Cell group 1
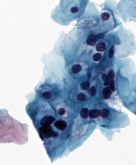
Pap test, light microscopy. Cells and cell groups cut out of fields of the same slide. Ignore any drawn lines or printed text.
LSIL.
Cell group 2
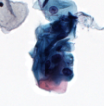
LSIL. Category: epithelial cell abnormality, squamous.
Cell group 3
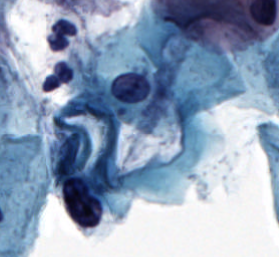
LSIL.
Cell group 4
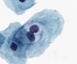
The finding here is LSIL.
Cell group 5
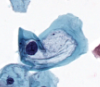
Seen here: LSIL (category: epithelial cell abnormality, squamous).
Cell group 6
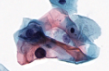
LSIL. Category: epithelial cell abnormality, squamous.